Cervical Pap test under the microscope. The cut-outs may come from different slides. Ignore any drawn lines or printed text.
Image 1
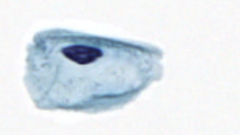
{"finding": "intermediate squamous cell(s)", "category": "normal cellular component"}
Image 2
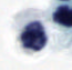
{"finding": "lymphocyte(s)"}
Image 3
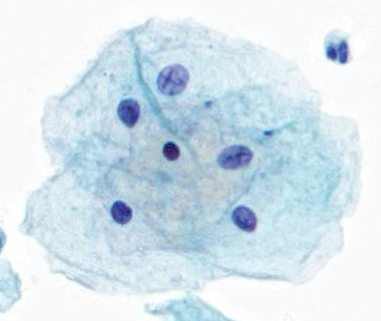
{"finding": "intermediate squamous cell(s)", "category": "normal cellular component"}
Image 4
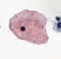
{"finding": "superficial squamous cell(s)", "category": "normal cellular component"}
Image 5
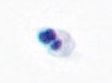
{"finding": "neutrophil(s)"}
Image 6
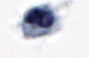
{"finding": "neutrophil(s)"}
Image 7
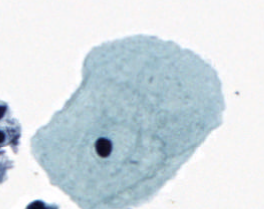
{"finding": "superficial squamous cell(s)", "category": "normal cellular component"}
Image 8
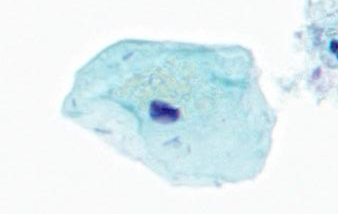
{"finding": "intermediate squamous cell(s)", "category": "normal cellular component"}